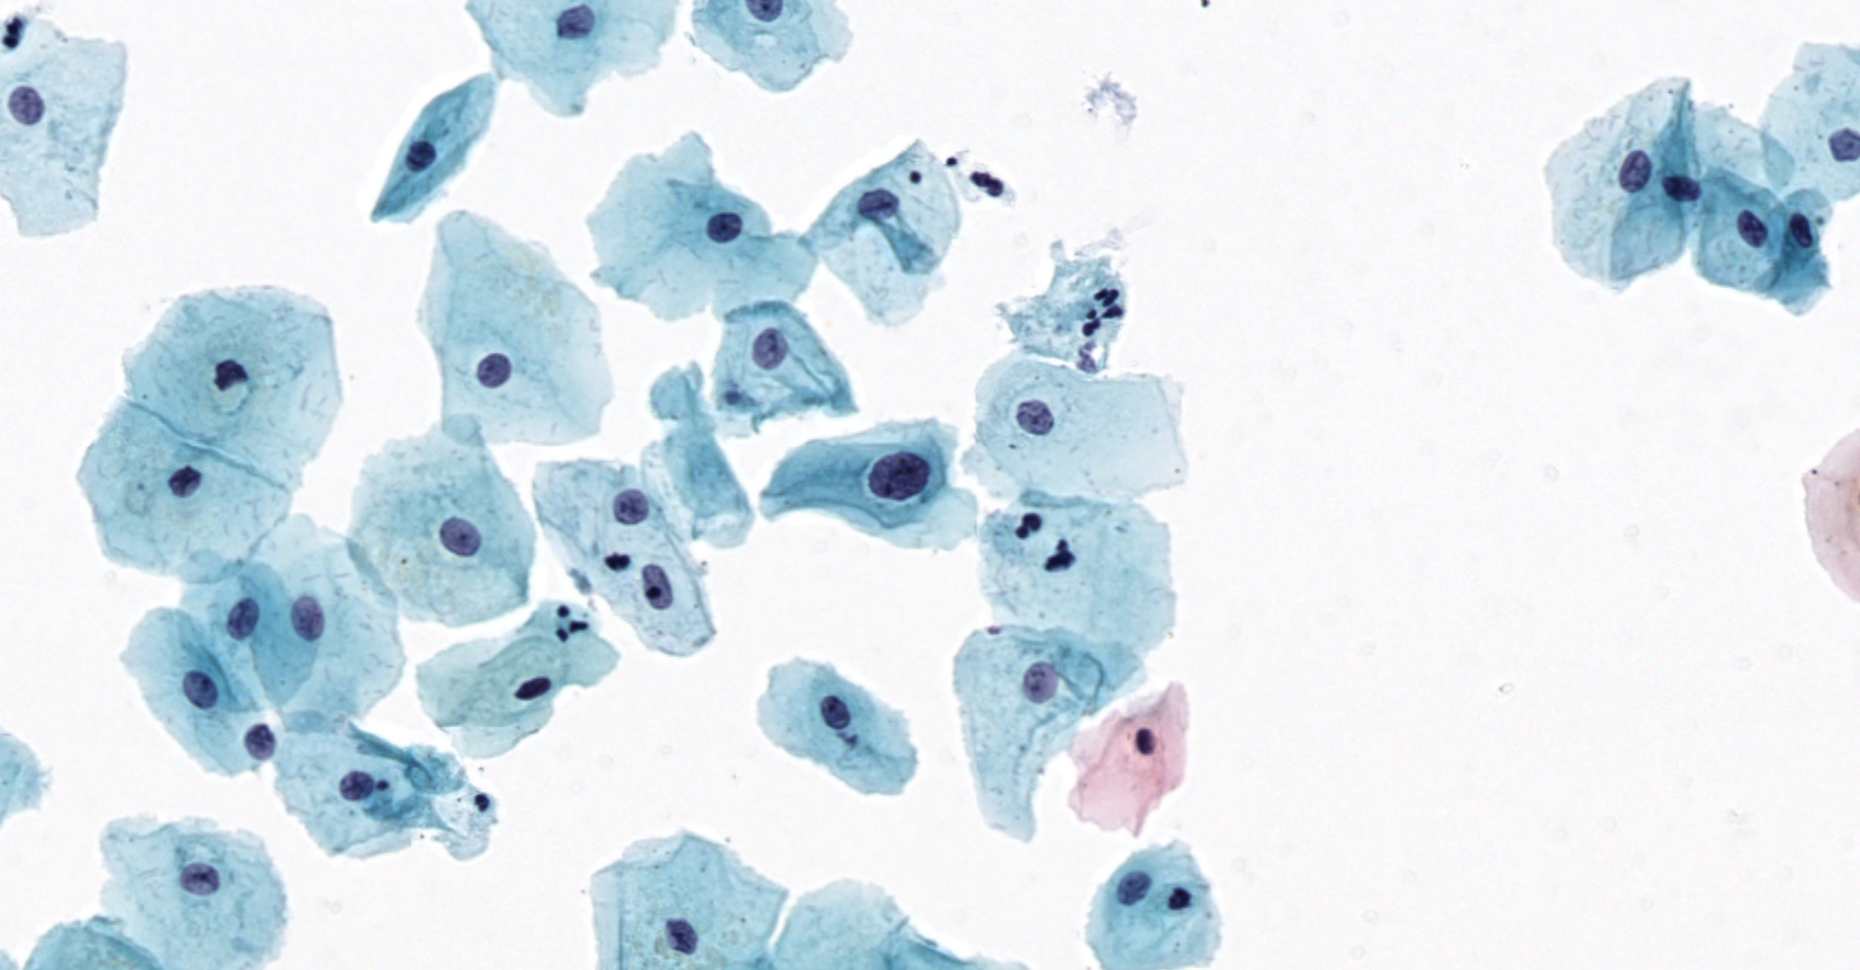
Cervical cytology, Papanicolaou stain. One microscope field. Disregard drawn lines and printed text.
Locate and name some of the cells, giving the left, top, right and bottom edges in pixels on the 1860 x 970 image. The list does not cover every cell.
Intermediate squamous cell(s) at left=24, top=272, right=334, bottom=595
Intermediate squamous cell(s) at left=54, top=755, right=354, bottom=970
Intermediate squamous cell(s) at left=363, top=211, right=671, bottom=501
Intermediate squamous cell(s) at left=699, top=272, right=903, bottom=431
ASC-US at left=708, top=410, right=1014, bottom=587
Intermediate squamous cell(s) at left=885, top=595, right=1263, bottom=827
Intermediate squamous cell(s) at left=1073, top=834, right=1261, bottom=970
Intermediate squamous cell(s) at left=1514, top=23, right=1856, bottom=327